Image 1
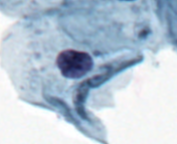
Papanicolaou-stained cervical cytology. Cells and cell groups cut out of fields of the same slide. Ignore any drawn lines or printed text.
Finding: intermediate squamous cell(s)
Category: normal cellular component
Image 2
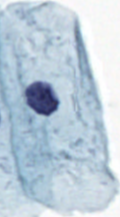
Finding: intermediate squamous cell(s)
Category: normal cellular component
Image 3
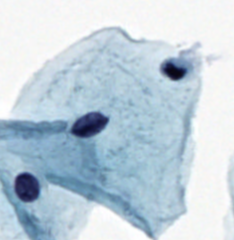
Finding: superficial squamous cell(s)
Category: normal cellular component